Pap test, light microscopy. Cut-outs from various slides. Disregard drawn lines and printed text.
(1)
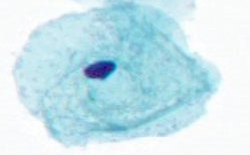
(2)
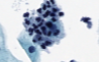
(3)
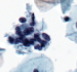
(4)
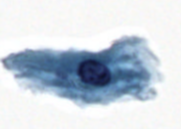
Image 1: intermediate squamous cell(s)
Image 2: neutrophil(s)
Image 3: neutrophil(s)
Image 4: intermediate squamous cell(s)